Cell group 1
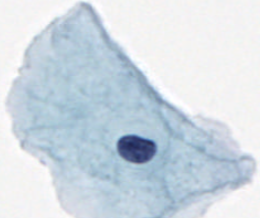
Pap test, light microscopy.
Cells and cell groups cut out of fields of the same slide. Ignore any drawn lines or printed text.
Finding: intermediate squamous cell(s)
Category: normal cellular component
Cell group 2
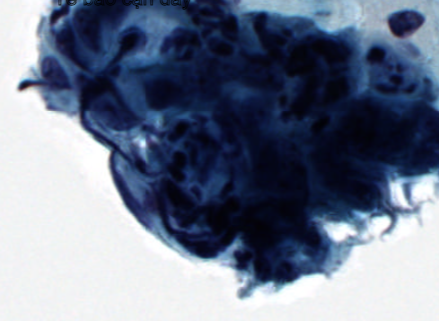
Finding: squamous cell(s) with repair
Category: non-neoplastic finding
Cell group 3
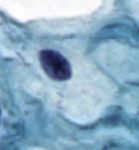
Finding: intermediate squamous cell(s)
Category: normal cellular component
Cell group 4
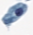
Finding: squamous metaplasia
Category: non-neoplastic finding
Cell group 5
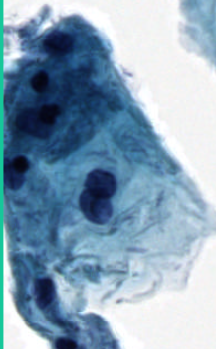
Finding: intermediate squamous cell(s)
Category: normal cellular component
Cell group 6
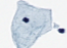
Finding: superficial squamous cell(s)
Category: normal cellular component
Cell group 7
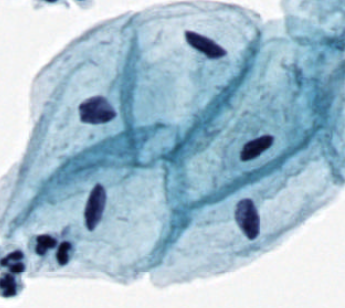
Finding: superficial squamous cell(s)
Category: normal cellular component
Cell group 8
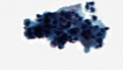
Finding: squamous cell(s) with repair
Category: non-neoplastic finding